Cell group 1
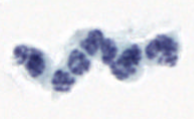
Cervical cytology, Papanicolaou stain.
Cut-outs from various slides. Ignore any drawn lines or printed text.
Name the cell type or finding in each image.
The finding here is polymorphonuclear neutrophil(s).
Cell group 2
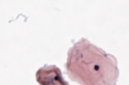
This shows superficial squamous cell(s).
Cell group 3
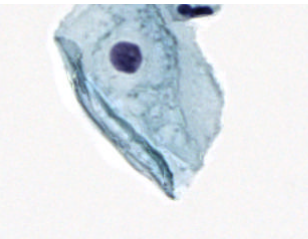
Intermediate squamous cell(s). Category: normal cellular component.
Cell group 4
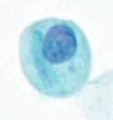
This shows squamous metaplasia.
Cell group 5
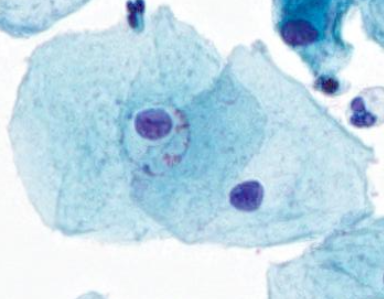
The finding here is intermediate squamous cell(s).
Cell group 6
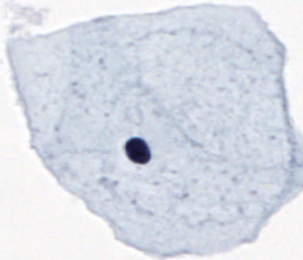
Superficial squamous cell(s).